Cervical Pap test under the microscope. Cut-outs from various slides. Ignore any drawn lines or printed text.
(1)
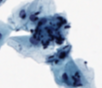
Read as fungal organisms morphologically consistent with Candida spp.
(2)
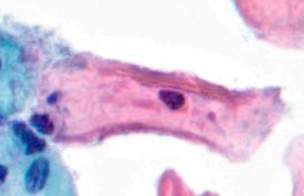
Seen here: superficial squamous cell(s) (category: normal cellular component).
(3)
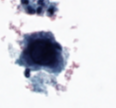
Read as cellular changes consistent with herpes simplex virus.
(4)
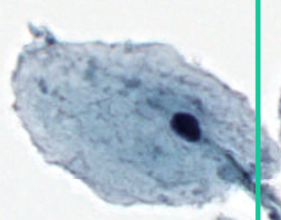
Intermediate squamous cell(s). Category: normal cellular component.
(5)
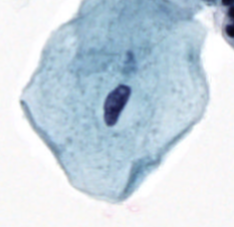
The finding here is intermediate squamous cell(s).
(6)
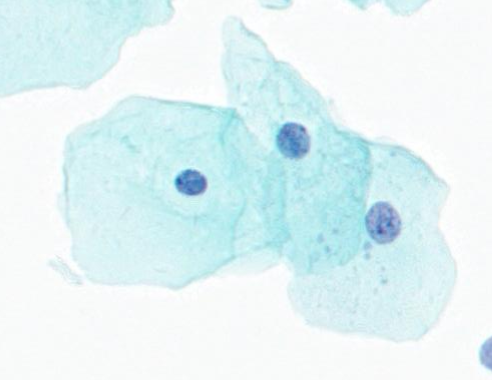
Intermediate squamous cell(s).